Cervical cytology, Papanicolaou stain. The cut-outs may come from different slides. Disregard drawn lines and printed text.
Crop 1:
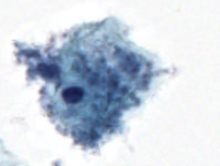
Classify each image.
The finding here is shift in flora suggestive of bacterial vaginosis.
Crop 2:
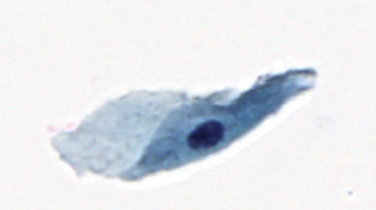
Seen here: superficial squamous cell(s) (category: normal cellular component).
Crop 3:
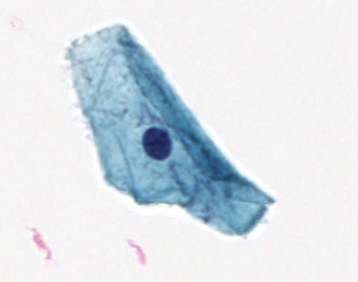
Interpretation: intermediate squamous cell(s).